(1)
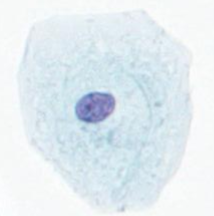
Pap test, light microscopy.
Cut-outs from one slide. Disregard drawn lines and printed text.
Intermediate squamous cell(s).
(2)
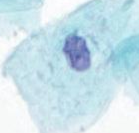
This shows intermediate squamous cell(s).